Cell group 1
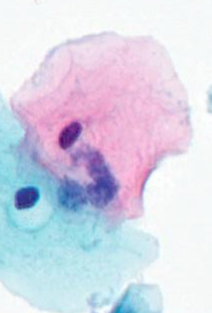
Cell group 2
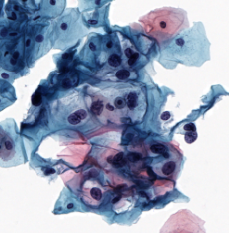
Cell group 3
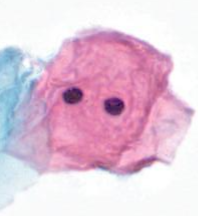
Cervical cytology, Papanicolaou stain.
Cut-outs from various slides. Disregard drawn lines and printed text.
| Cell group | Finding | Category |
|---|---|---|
| 1 | superficial squamous cell(s) | normal cellular component |
| 2 | low-grade squamous intraepithelial lesion (LSIL) | epithelial cell abnormality, squamous |
| 3 | superficial squamous cell(s) | normal cellular component |